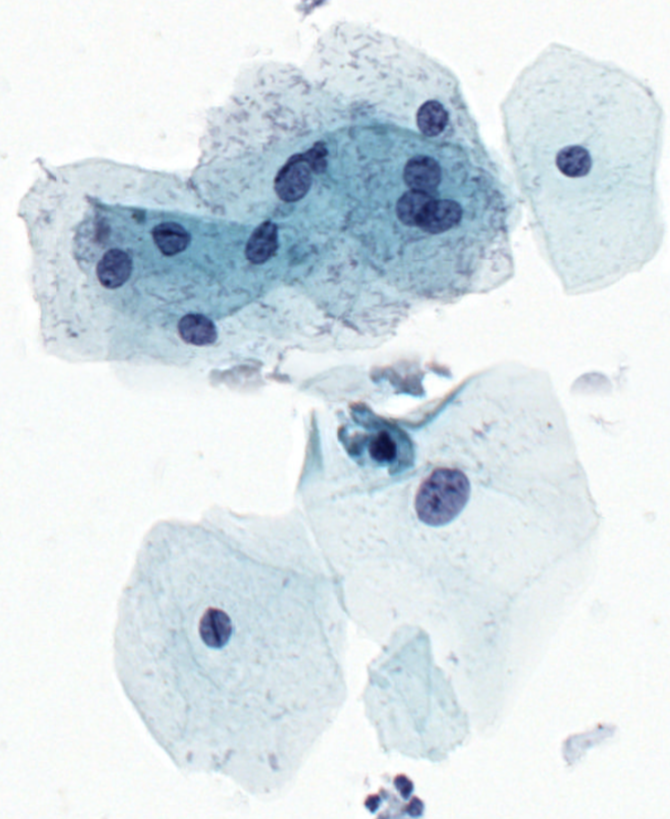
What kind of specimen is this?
Papanicolaou-stained cervical cytology.
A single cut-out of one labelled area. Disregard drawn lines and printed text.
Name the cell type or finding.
Seen here: intermediate squamous cell(s) (category: normal cellular component).